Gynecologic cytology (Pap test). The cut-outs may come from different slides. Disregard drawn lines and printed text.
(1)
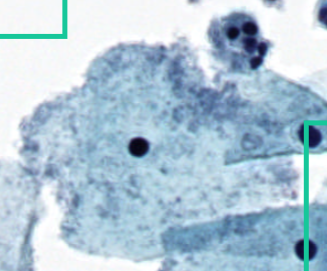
Read as shift in flora suggestive of bacterial vaginosis.
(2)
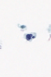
Read as neutrophil(s).